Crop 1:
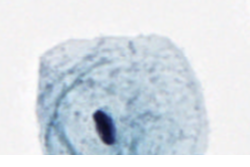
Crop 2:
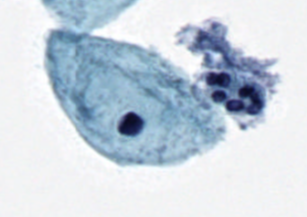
Cervical Pap test under the microscope.
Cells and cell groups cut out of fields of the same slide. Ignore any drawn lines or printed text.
Crop 1: superficial squamous cell(s)
Crop 2: superficial squamous cell(s)